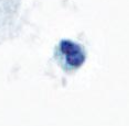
Cervical cytology, Papanicolaou stain.
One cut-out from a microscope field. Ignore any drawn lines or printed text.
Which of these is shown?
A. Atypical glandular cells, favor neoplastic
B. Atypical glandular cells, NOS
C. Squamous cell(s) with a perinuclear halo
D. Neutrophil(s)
D. Neutrophil(s)